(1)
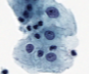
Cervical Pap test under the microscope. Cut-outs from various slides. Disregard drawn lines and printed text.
This shows squamous cell(s) with repair.
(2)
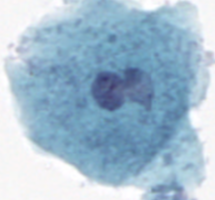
Intermediate squamous cell(s).
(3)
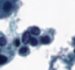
The finding here is atypical endocervical cells, favor neoplastic.
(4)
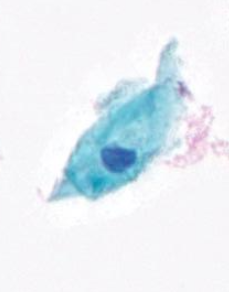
Read as atypical squamous cells, cannot exclude HSIL (ASC-H).
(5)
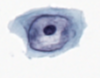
Read as LSIL.
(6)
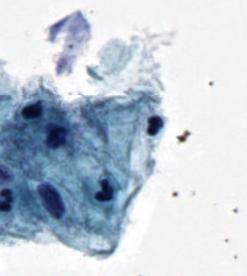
Intermediate squamous cell(s). Category: normal cellular component.
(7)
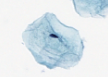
Superficial squamous cell(s).
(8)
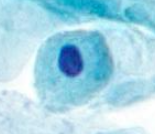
Interpretation: intermediate squamous cell(s).